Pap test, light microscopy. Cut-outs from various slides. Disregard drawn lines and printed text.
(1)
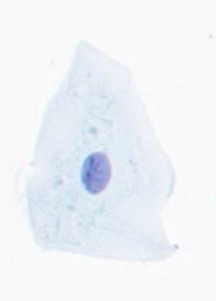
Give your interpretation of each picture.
Seen here: intermediate squamous cell(s) (category: normal cellular component).
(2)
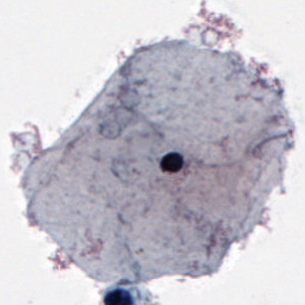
Read as superficial squamous cell(s).
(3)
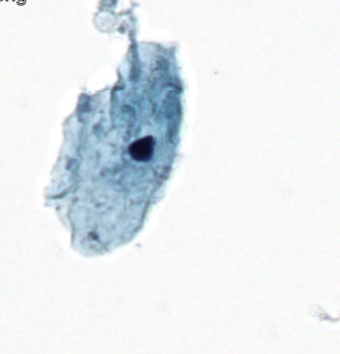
Seen here: superficial squamous cell(s) (category: normal cellular component).
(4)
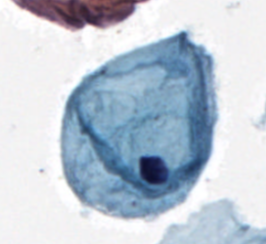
Intermediate squamous cell(s). Category: normal cellular component.